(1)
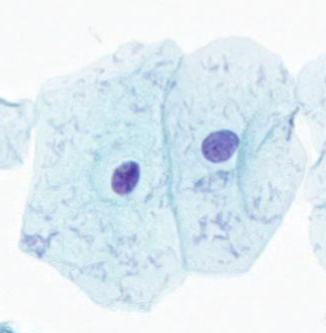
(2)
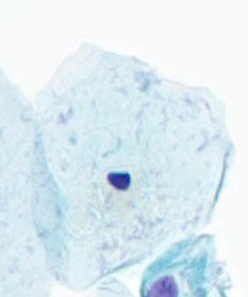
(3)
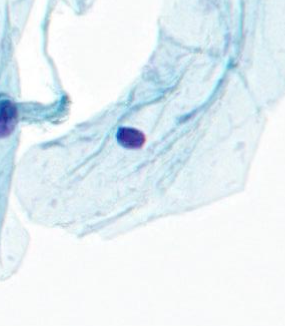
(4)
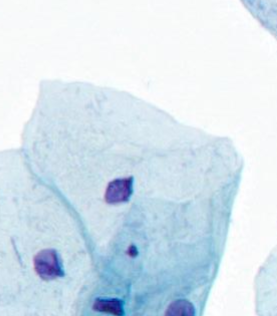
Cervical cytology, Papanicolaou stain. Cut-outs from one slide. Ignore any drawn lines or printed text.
Image 1: ASC-US
Image 2: superficial squamous cell(s)
Image 3: ASC-US
Image 4: superficial squamous cell(s)